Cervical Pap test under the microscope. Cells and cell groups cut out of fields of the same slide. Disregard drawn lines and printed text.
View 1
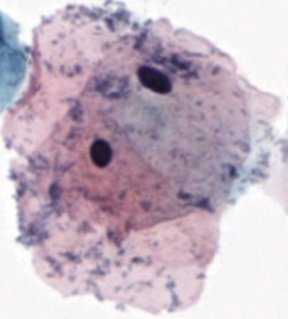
The finding here is superficial squamous cell(s).
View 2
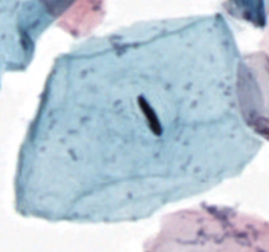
Seen here: superficial squamous cell(s) (category: normal cellular component).
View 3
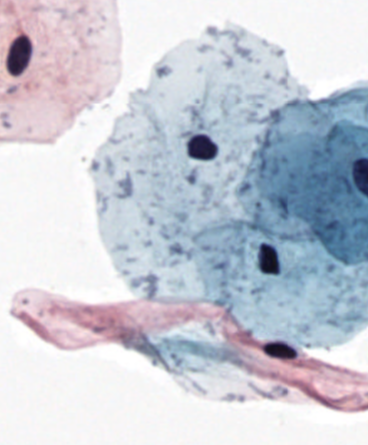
Superficial squamous cell(s). Category: normal cellular component.
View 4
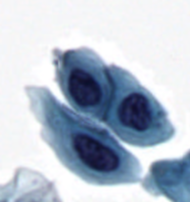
The finding here is squamous metaplasia.
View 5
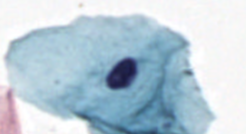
Superficial squamous cell(s). Category: normal cellular component.
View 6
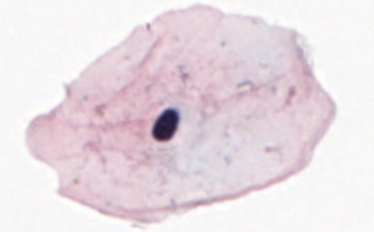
The finding here is superficial squamous cell(s).